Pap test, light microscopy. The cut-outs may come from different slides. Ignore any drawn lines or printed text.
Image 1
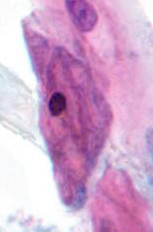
Finding: superficial squamous cell(s)
Category: normal cellular component
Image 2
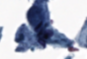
Finding: shift in flora suggestive of bacterial vaginosis
Category: organism
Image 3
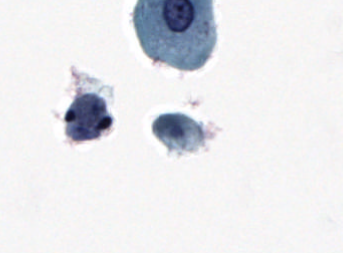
Finding: Trichomonas vaginalis
Category: organism
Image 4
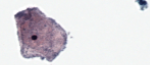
Finding: superficial squamous cell(s)
Category: normal cellular component